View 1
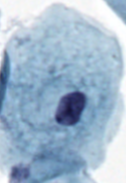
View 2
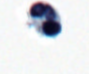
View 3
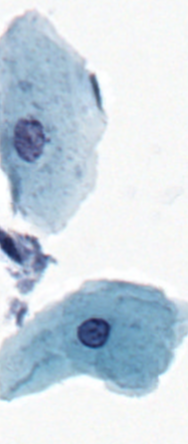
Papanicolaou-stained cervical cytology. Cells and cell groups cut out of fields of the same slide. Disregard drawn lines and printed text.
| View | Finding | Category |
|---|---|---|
| 1 | intermediate squamous cell(s) | normal cellular component |
| 2 | neutrophil(s) | - |
| 3 | intermediate squamous cell(s) | normal cellular component |